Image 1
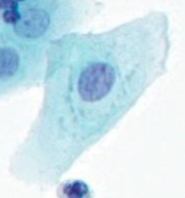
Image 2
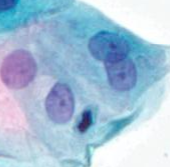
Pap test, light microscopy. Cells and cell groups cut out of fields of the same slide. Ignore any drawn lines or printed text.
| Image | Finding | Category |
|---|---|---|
| 1 | intermediate squamous cell(s) | normal cellular component |
| 2 | intermediate squamous cell(s) | normal cellular component |